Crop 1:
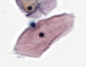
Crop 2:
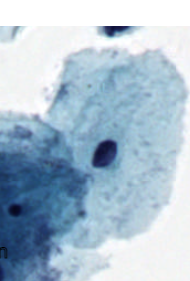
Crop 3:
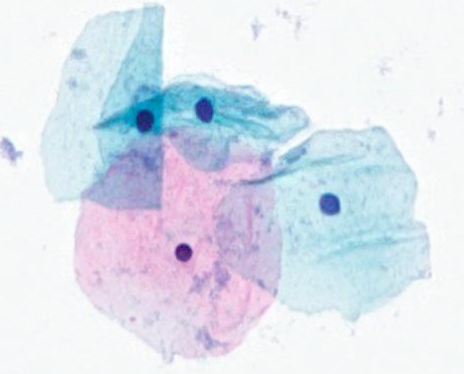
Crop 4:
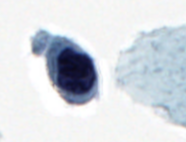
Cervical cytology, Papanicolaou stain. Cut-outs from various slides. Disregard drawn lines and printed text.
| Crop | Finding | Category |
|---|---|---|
| 1 | superficial squamous cell(s) | normal cellular component |
| 2 | intermediate squamous cell(s) | normal cellular component |
| 3 | superficial squamous cell(s) | normal cellular component |
| 4 | ASC-H | epithelial cell abnormality, squamous |